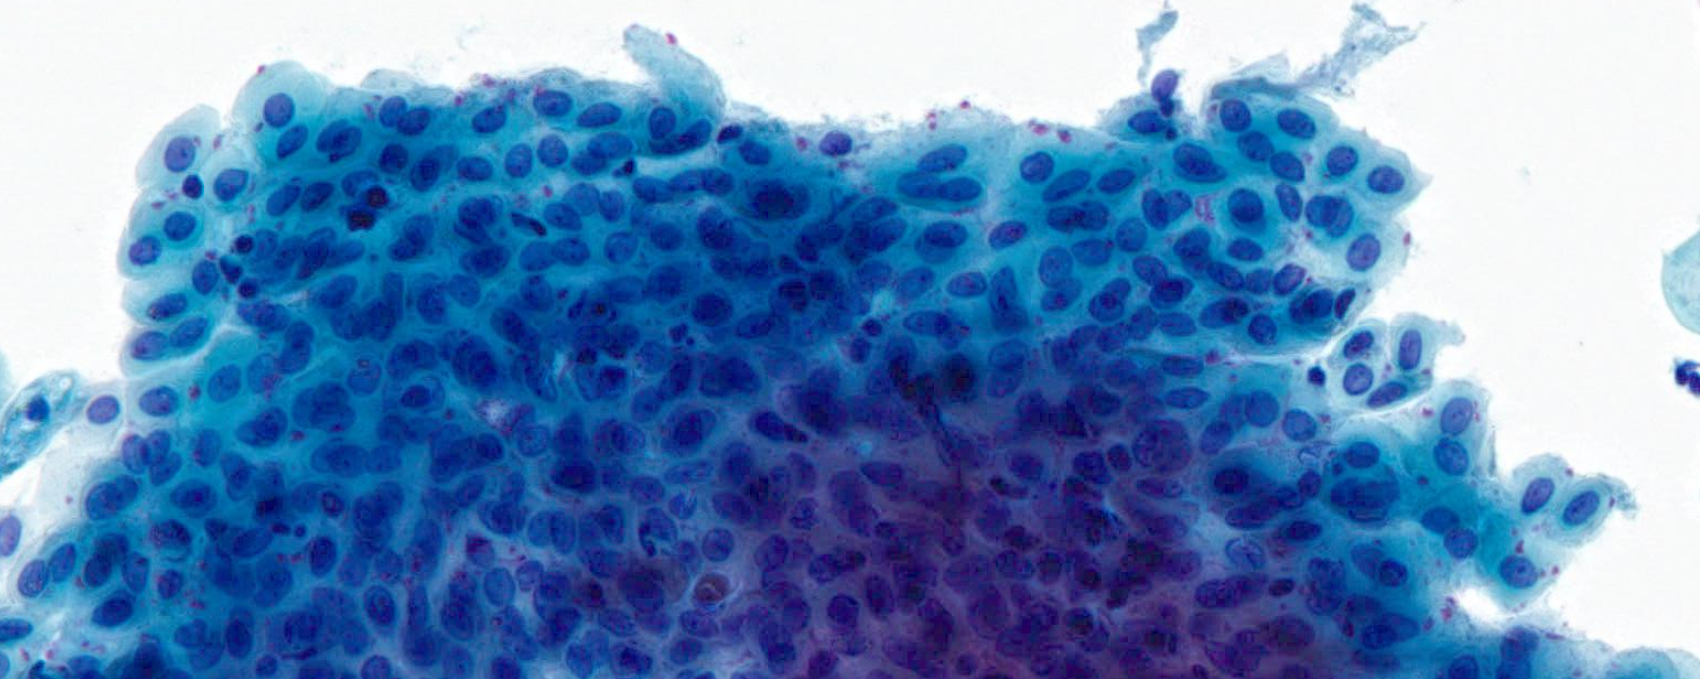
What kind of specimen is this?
Cervical cytology, Papanicolaou stain.
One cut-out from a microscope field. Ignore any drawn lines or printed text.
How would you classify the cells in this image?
Interpretation: squamous metaplasia.